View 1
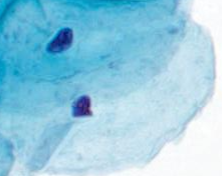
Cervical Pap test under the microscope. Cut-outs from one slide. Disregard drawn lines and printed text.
Superficial squamous cell(s).
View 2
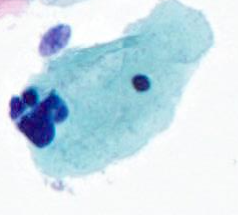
Read as superficial squamous cell(s).
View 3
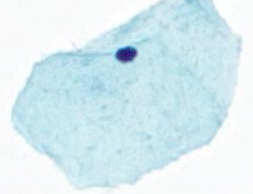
Superficial squamous cell(s). Category: normal cellular component.